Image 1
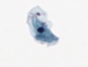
Papanicolaou-stained cervical cytology.
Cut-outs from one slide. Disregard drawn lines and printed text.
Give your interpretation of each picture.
This shows intermediate squamous cell(s).
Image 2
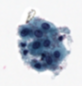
Parabasal cell(s). Category: normal cellular component.
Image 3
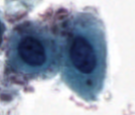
Basal cell(s).
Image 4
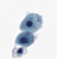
This shows parabasal cell(s).
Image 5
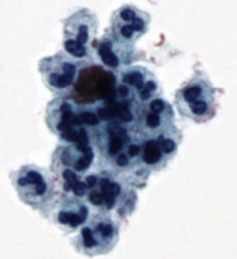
Read as polymorphonuclear neutrophil(s).
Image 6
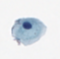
Interpretation: parabasal cell(s).
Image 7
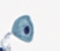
Parabasal cell(s). Category: normal cellular component.
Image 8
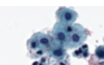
Read as parabasal cell(s).